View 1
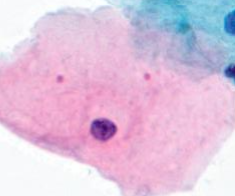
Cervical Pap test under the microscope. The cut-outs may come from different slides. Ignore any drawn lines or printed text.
{"finding": "superficial squamous cell(s)", "category": "normal cellular component"}
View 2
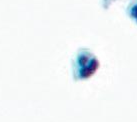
{"finding": "neutrophil(s)"}
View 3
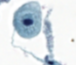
{"finding": "intermediate squamous cell(s)", "category": "normal cellular component"}